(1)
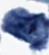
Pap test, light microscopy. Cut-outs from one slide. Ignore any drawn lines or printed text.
Finding: Gardnerella vaginalis (shift in flora suggestive of bacterial vaginosis)
Category: organism
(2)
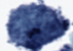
Finding: Gardnerella vaginalis (shift in flora suggestive of bacterial vaginosis)
Category: organism
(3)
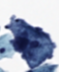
Finding: Gardnerella vaginalis (shift in flora suggestive of bacterial vaginosis)
Category: organism